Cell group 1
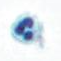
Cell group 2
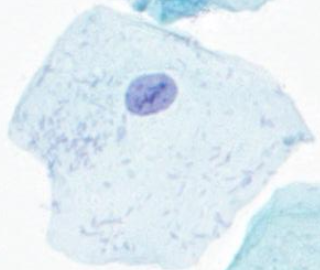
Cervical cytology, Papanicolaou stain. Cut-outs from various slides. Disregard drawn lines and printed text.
Cell group 1: polymorphonuclear neutrophil(s)
Cell group 2: intermediate squamous cell(s)